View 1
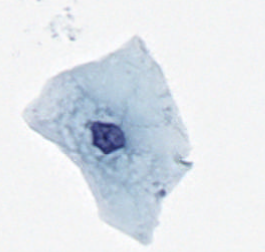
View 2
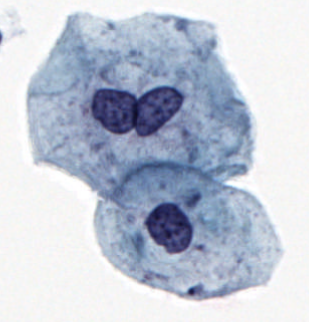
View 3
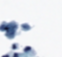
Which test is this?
Papanicolaou-stained cervical cytology.
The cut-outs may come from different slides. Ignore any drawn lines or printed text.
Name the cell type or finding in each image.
View 1: intermediate squamous cell(s)
View 2: LSIL
View 3: Trichomonas vaginalis